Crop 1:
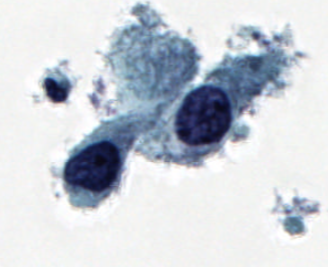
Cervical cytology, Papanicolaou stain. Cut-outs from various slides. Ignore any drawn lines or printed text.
Seen here: HSIL (category: epithelial cell abnormality, squamous).
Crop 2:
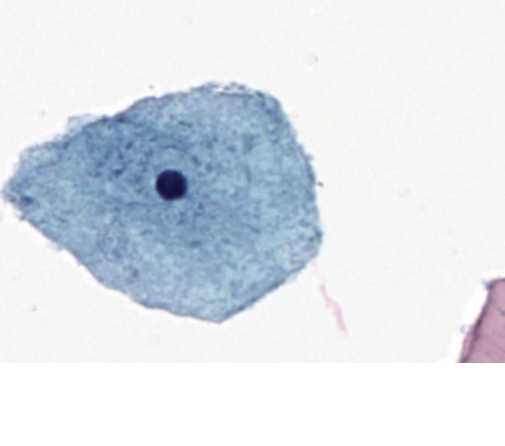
Superficial squamous cell(s).
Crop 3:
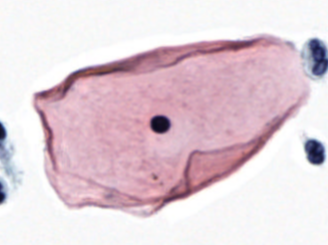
This shows superficial squamous cell(s).
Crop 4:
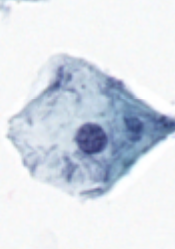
The finding here is intermediate squamous cell(s).
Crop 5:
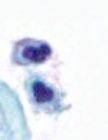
The finding here is polymorphonuclear neutrophil(s).
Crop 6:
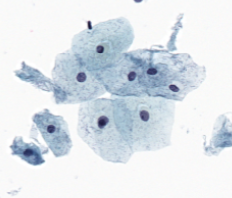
Intermediate squamous cell(s). Category: normal cellular component.